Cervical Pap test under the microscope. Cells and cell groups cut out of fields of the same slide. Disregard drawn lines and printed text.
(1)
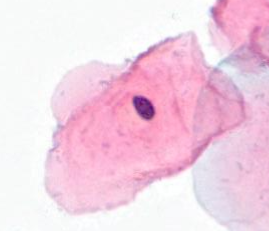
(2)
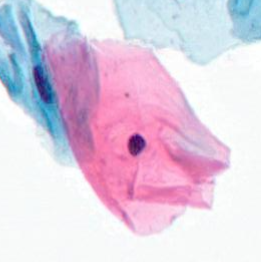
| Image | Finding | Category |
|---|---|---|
| 1 | superficial squamous cell(s) | normal cellular component |
| 2 | superficial squamous cell(s) | normal cellular component |